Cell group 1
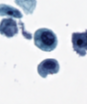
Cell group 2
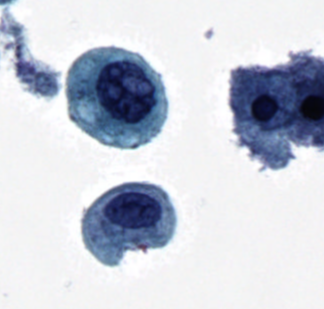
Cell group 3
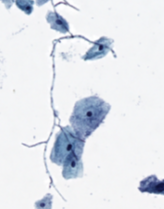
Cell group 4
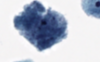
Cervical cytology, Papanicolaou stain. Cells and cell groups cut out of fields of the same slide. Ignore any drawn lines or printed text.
Cell group 1: atypical squamous cells, cannot exclude HSIL (ASC-H)
Cell group 2: atypical squamous cells, cannot exclude HSIL (ASC-H)
Cell group 3: fungal organisms morphologically consistent with Candida spp.
Cell group 4: Gardnerella vaginalis (shift in flora suggestive of bacterial vaginosis)